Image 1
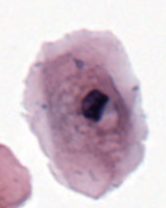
Cervical cytology, Papanicolaou stain.
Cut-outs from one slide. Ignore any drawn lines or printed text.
This shows superficial squamous cell(s).
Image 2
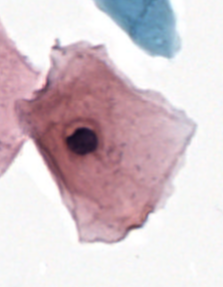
This shows superficial squamous cell(s).
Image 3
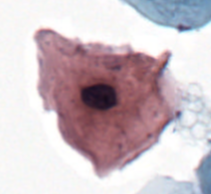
This shows ASC-US.